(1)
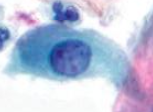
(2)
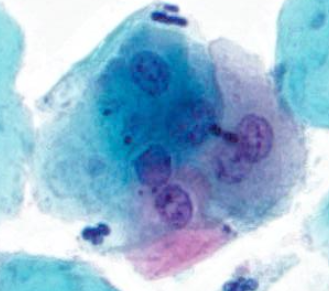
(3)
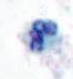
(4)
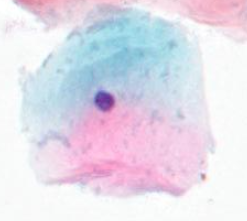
Pap test, light microscopy.
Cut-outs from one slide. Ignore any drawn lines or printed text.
{"image_1": "squamous metaplasia", "image_2": "squamous cell(s) with repair", "image_3": "neutrophil(s)", "image_4": "superficial squamous cell(s)"}